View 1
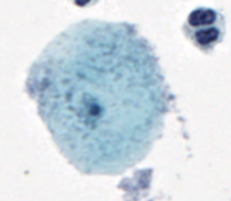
Cervical Pap test under the microscope.
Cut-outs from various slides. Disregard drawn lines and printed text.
Finding: superficial squamous cell(s)
Category: normal cellular component
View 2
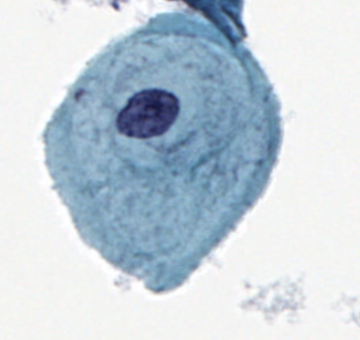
Finding: intermediate squamous cell(s)
Category: normal cellular component
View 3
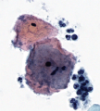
Finding: superficial squamous cell(s)
Category: normal cellular component
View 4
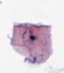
Finding: superficial squamous cell(s)
Category: normal cellular component